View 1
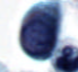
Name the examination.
Papanicolaou-stained cervical cytology.
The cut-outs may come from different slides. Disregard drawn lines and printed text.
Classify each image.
Seen here: basal cell(s) (category: normal cellular component).
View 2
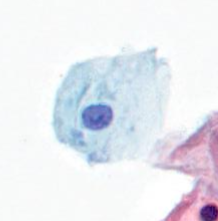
Seen here: intermediate squamous cell(s) (category: normal cellular component).
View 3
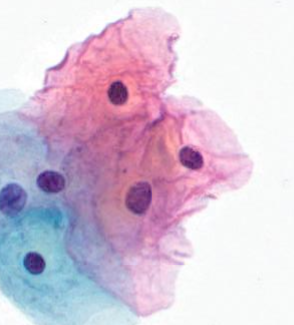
The finding here is superficial squamous cell(s).
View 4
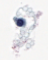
Read as squamous metaplasia.
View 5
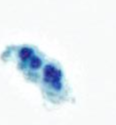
Interpretation: polymorphonuclear neutrophil(s).